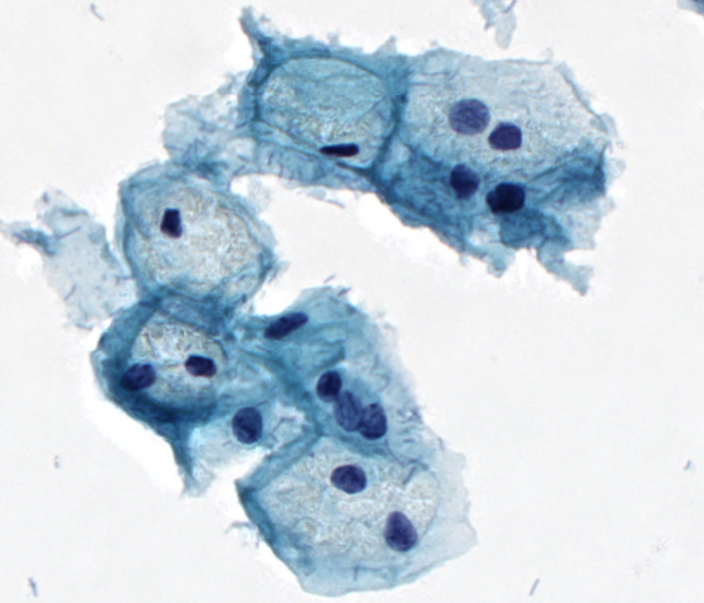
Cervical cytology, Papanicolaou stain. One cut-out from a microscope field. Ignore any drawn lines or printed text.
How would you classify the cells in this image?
Seen here: intermediate squamous cell(s) (category: normal cellular component).